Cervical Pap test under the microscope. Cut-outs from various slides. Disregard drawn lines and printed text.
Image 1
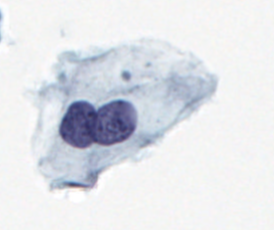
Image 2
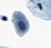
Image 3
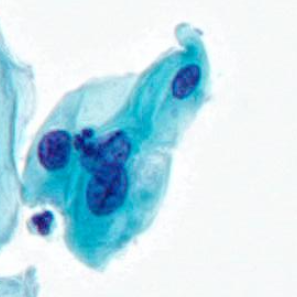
Image 1: atypical squamous cells of undetermined significance (ASC-US)
Image 2: parabasal cell(s)
Image 3: ASC-H